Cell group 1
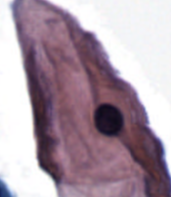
Papanicolaou-stained cervical cytology.
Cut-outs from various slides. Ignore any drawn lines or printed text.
Interpretation: superficial squamous cell(s).
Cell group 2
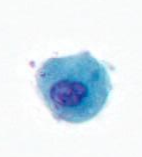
The finding here is HSV-infected cell(s).
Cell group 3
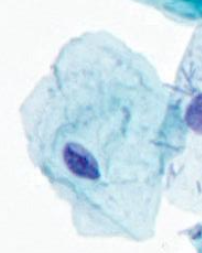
This shows superficial squamous cell(s).
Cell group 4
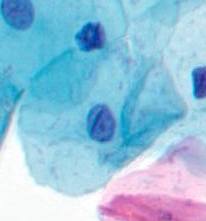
Read as intermediate squamous cell(s).
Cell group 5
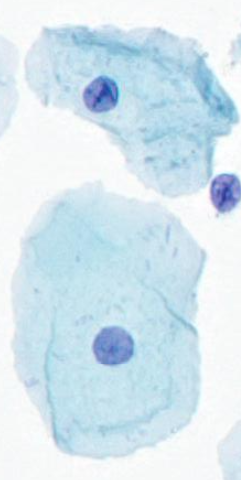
Intermediate squamous cell(s). Category: normal cellular component.